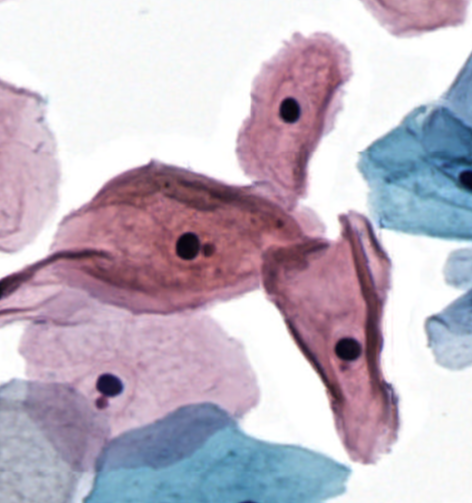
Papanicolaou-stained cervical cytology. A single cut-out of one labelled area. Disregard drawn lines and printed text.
Finding: superficial squamous cell(s)
Category: normal cellular component